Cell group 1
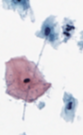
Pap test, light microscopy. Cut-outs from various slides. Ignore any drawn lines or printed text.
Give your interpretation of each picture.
Candida spp. Category: organism.
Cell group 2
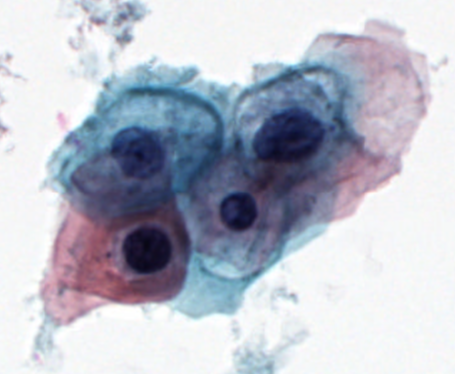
Low-grade squamous intraepithelial lesion (LSIL). Category: epithelial cell abnormality, squamous.
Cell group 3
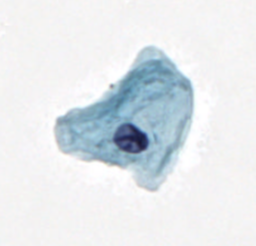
Interpretation: intermediate squamous cell(s).
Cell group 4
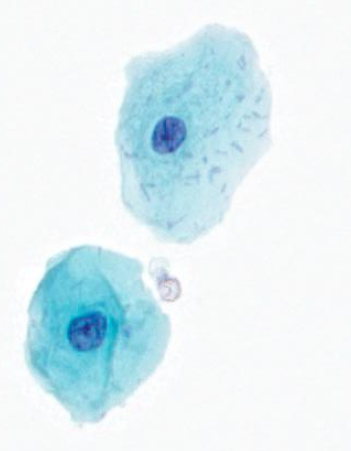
This shows intermediate squamous cell(s).
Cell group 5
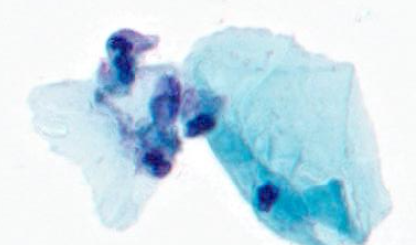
Superficial squamous cell(s). Category: normal cellular component.
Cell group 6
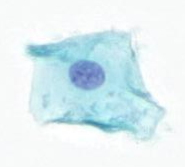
Seen here: intermediate squamous cell(s) (category: normal cellular component).